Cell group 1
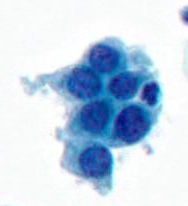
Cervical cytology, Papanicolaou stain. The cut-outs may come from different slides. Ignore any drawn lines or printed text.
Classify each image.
Squamous metaplasia.
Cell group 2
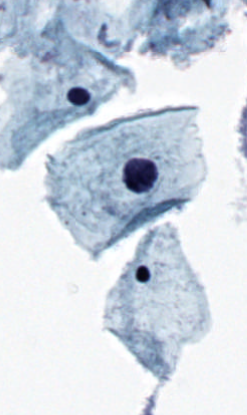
Read as intermediate squamous cell(s).
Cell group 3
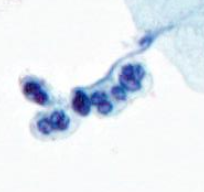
The finding here is polymorphonuclear neutrophil(s).
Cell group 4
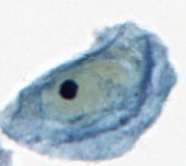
This shows superficial squamous cell(s).
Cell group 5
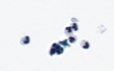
Read as polymorphonuclear neutrophil(s).